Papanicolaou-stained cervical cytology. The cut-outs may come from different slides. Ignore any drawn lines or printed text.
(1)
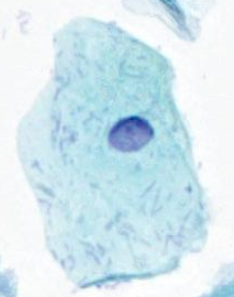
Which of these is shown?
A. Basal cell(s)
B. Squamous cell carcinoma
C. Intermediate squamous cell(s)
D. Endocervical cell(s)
C. Intermediate squamous cell(s)
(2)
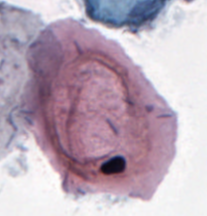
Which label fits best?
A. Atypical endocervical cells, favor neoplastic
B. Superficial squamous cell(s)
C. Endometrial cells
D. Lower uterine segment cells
B. Superficial squamous cell(s)